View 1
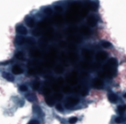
Gynecologic cytology (Pap test).
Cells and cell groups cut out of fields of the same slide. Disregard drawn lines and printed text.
Finding: endocervical glandular cell(s)
Category: normal cellular component
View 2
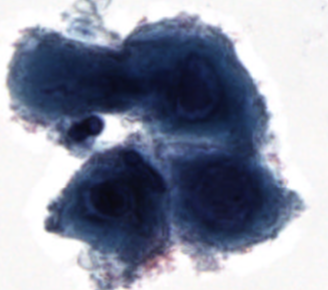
Finding: cell(s) infected with herpes simplex virus (HSV)
Category: organism
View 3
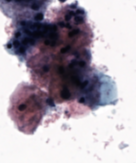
Finding: Gardnerella vaginalis (shift in flora suggestive of bacterial vaginosis)
Category: organism
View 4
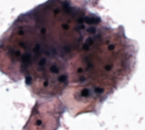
Finding: Gardnerella vaginalis (shift in flora suggestive of bacterial vaginosis)
Category: organism
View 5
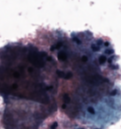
Finding: Gardnerella vaginalis (shift in flora suggestive of bacterial vaginosis)
Category: organism